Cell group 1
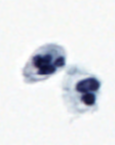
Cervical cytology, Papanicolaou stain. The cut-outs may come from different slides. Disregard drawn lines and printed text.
{"finding": "neutrophil(s)"}
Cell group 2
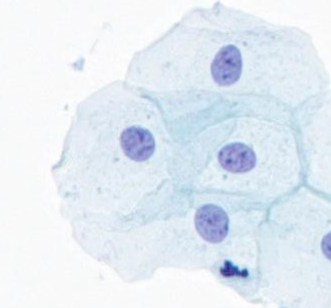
{"finding": "intermediate squamous cell(s)", "category": "normal cellular component"}
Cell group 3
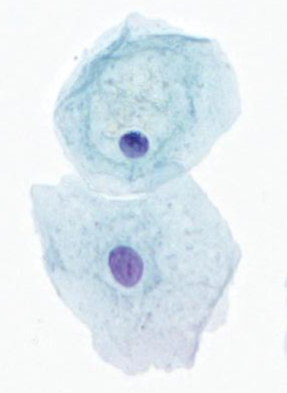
{"finding": "intermediate squamous cell(s)", "category": "normal cellular component"}
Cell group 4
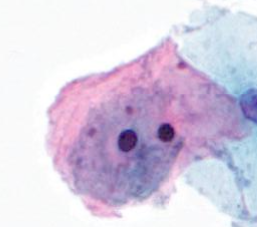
{"finding": "superficial squamous cell(s)", "category": "normal cellular component"}
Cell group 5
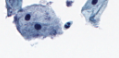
{"finding": "Gardnerella vaginalis", "category": "organism"}
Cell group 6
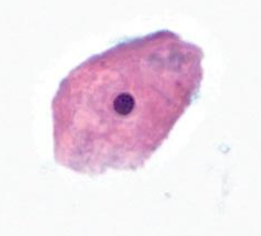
{"finding": "superficial squamous cell(s)", "category": "normal cellular component"}
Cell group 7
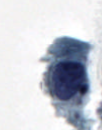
{"finding": "atypical glandular cells, NOS", "category": "epithelial cell abnormality, glandular"}
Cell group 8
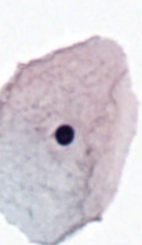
{"finding": "superficial squamous cell(s)", "category": "normal cellular component"}